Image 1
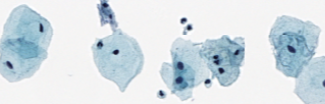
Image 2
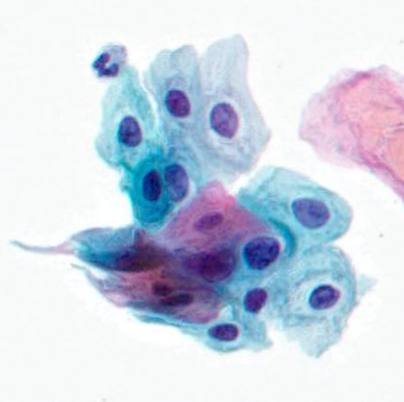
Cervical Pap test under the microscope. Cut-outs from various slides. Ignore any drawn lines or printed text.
Image 1: intermediate squamous cell(s)
Image 2: low-grade squamous intraepithelial lesion (LSIL)